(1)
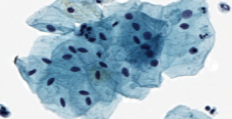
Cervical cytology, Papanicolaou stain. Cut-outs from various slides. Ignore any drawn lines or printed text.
Finding: intermediate squamous cell(s)
Category: normal cellular component
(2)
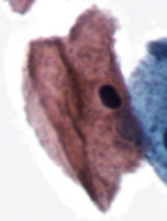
Finding: superficial squamous cell(s)
Category: normal cellular component
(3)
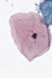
Finding: superficial squamous cell(s)
Category: normal cellular component
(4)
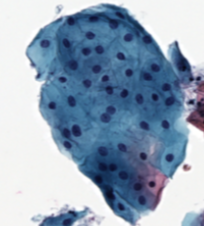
Finding: intermediate squamous cell(s)
Category: normal cellular component
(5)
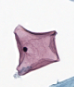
Finding: superficial squamous cell(s)
Category: normal cellular component